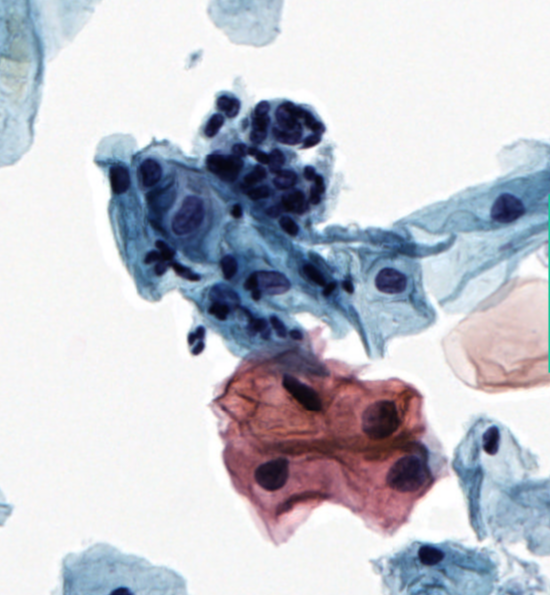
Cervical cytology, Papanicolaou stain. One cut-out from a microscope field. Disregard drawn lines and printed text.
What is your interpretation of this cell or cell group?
Read as low-grade squamous intraepithelial lesion (LSIL).